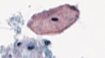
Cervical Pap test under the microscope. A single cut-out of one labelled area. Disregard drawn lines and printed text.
Seen here: superficial squamous cell(s) (category: normal cellular component).